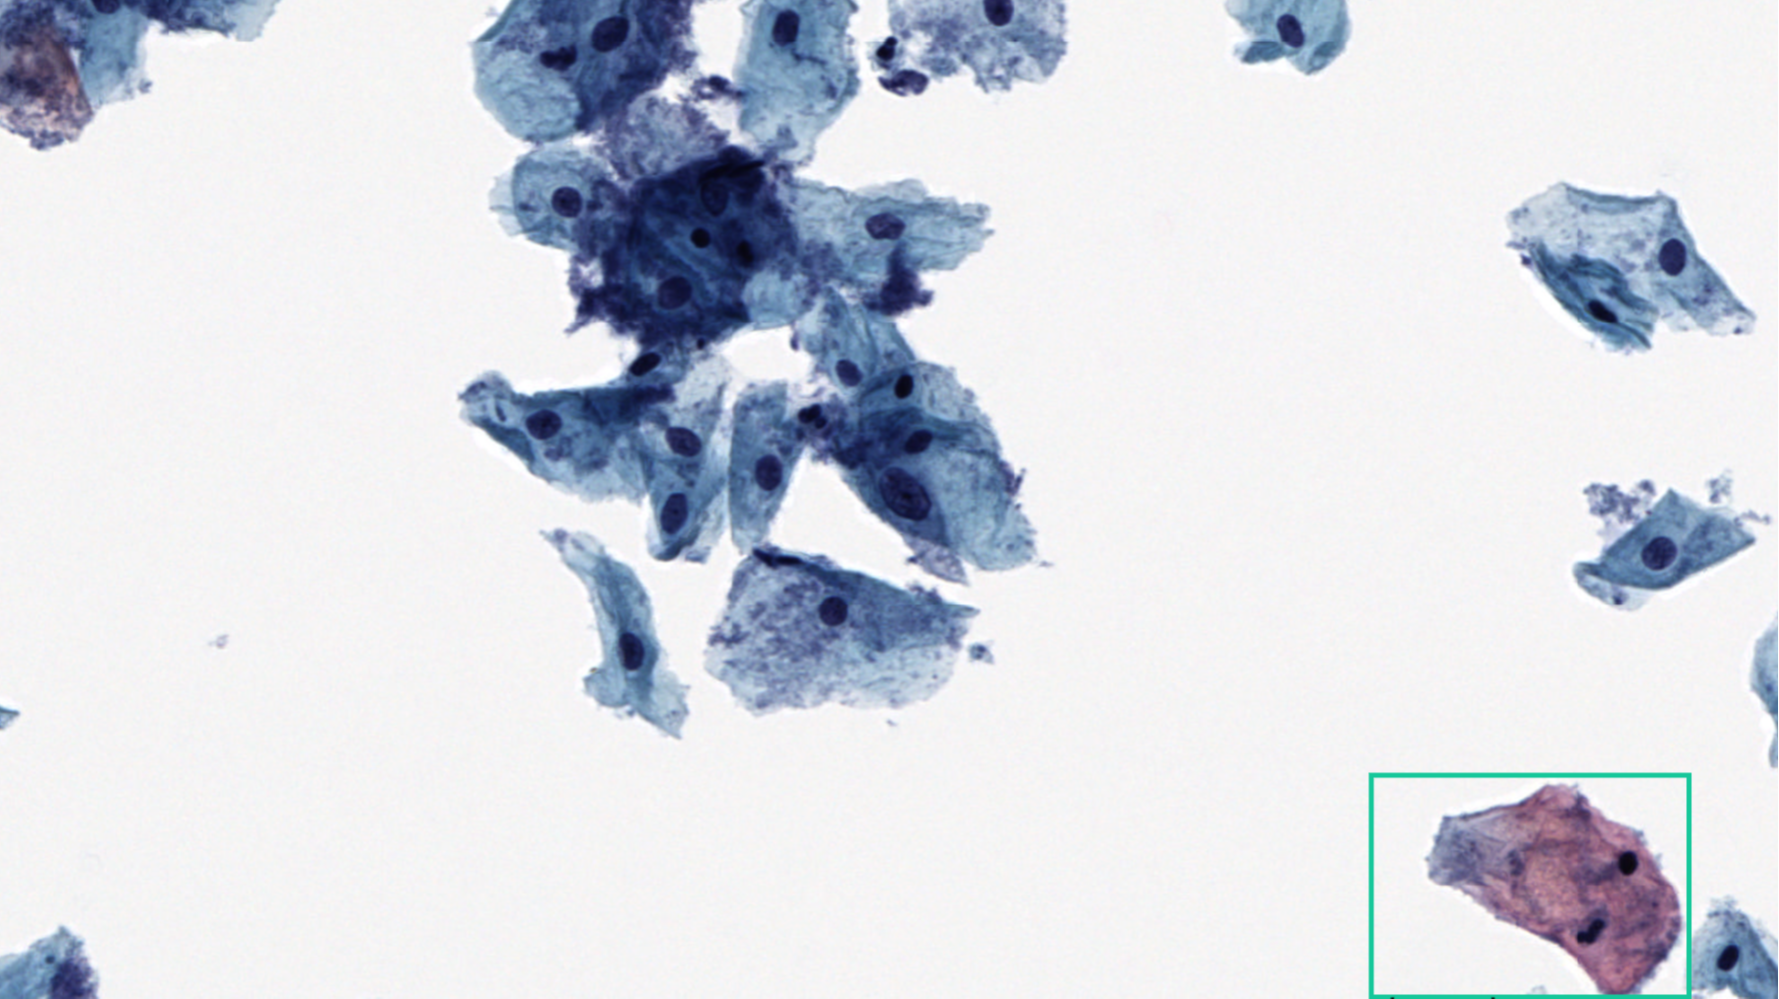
Cervical cytology, Papanicolaou stain.
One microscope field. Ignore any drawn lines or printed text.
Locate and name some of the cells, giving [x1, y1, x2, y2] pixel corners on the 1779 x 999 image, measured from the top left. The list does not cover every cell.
Superficial squamous cell(s) at [1372, 776, 1690, 998]